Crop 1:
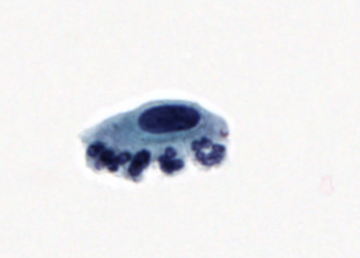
Papanicolaou-stained cervical cytology.
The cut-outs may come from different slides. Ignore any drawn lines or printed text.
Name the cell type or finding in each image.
The finding here is LSIL.
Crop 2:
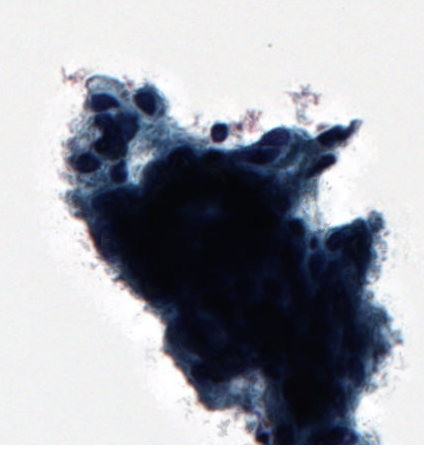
The finding here is atypical glandular cells, NOS.
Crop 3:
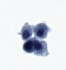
This shows atypical squamous cells, cannot exclude HSIL (ASC-H).
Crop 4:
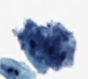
Interpretation: Gardnerella vaginalis (shift in flora suggestive of bacterial vaginosis).
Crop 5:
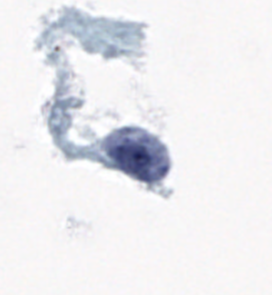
Endocervical cell(s). Category: normal cellular component.
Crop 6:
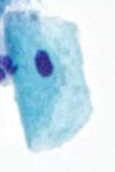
Intermediate squamous cell(s). Category: normal cellular component.